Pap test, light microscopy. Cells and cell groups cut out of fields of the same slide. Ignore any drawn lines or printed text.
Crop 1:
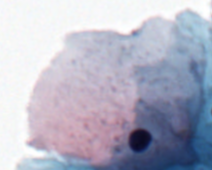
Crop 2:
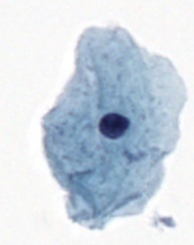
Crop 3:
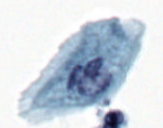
Crop 1: superficial squamous cell(s)
Crop 2: intermediate squamous cell(s)
Crop 3: intermediate squamous cell(s)